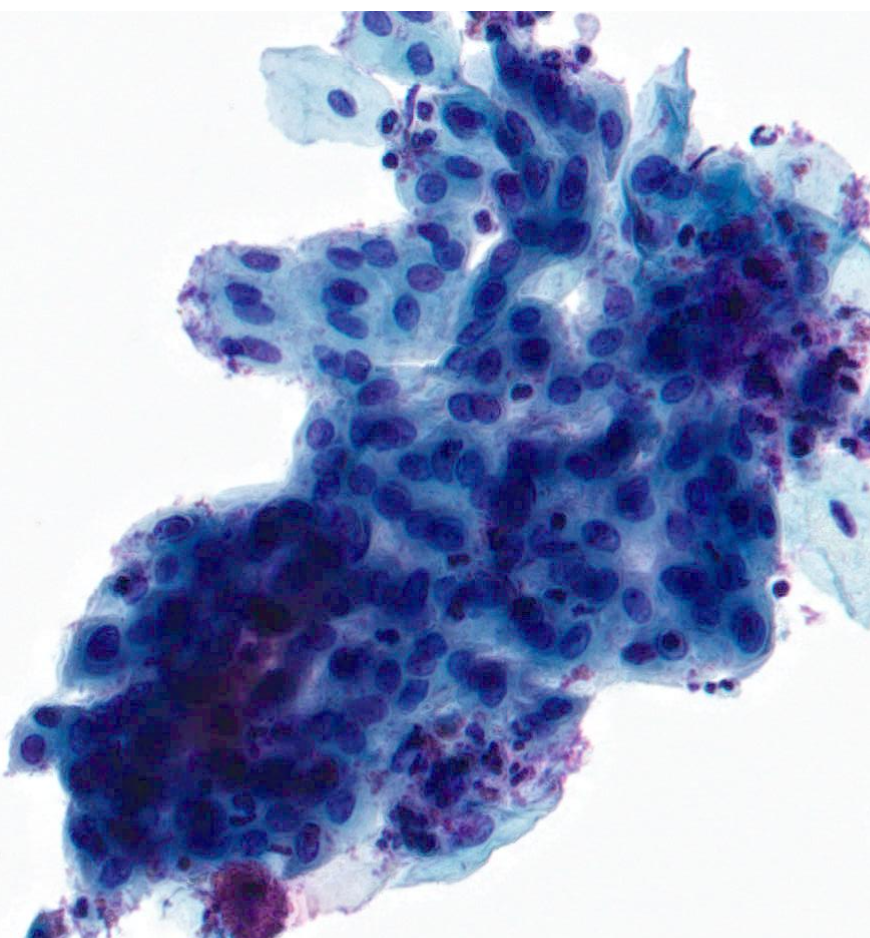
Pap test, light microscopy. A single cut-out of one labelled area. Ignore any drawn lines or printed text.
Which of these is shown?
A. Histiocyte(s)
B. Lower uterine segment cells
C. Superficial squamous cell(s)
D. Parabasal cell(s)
D. Parabasal cell(s)